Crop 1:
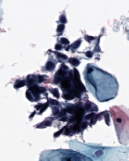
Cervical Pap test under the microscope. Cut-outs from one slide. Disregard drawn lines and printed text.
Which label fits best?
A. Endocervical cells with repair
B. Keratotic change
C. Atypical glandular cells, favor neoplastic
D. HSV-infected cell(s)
C. Atypical glandular cells, favor neoplastic
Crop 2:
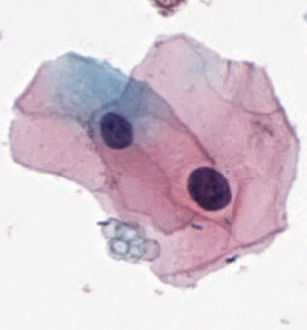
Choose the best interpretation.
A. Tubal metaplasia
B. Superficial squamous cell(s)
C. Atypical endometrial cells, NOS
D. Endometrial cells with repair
B. Superficial squamous cell(s)
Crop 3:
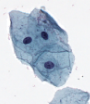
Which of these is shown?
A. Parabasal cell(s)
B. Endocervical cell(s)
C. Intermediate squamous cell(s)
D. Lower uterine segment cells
C. Intermediate squamous cell(s)